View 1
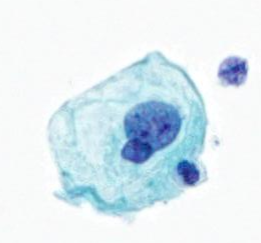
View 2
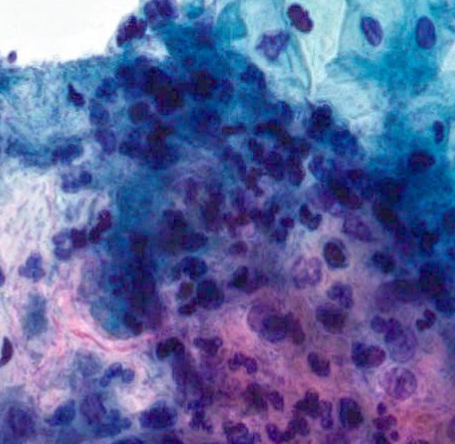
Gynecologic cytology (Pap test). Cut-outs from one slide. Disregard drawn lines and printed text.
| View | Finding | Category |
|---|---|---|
| 1 | low-grade squamous intraepithelial lesion (LSIL) | epithelial cell abnormality, squamous |
| 2 | intermediate squamous cell(s) | normal cellular component |